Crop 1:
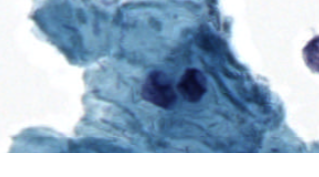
Papanicolaou-stained cervical cytology.
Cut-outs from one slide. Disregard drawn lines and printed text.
Finding: intermediate squamous cell(s)
Category: normal cellular component
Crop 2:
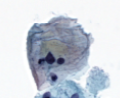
Finding: superficial squamous cell(s)
Category: normal cellular component
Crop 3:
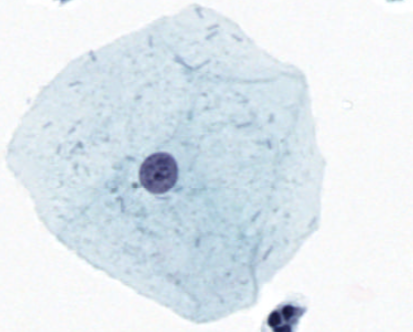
Finding: intermediate squamous cell(s)
Category: normal cellular component
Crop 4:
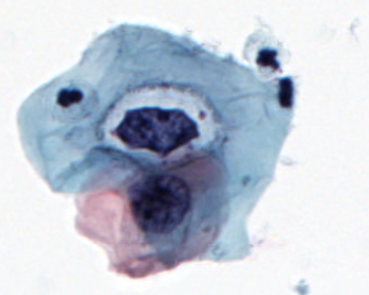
Finding: LSIL
Category: epithelial cell abnormality, squamous
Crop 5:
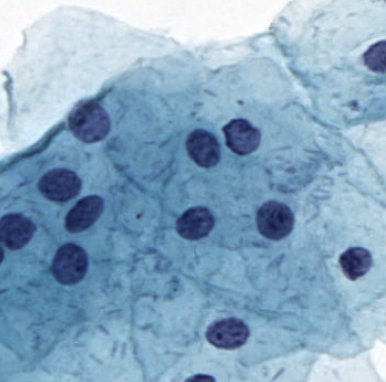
Finding: intermediate squamous cell(s)
Category: normal cellular component
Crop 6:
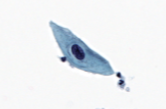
Finding: ASC-US
Category: epithelial cell abnormality, squamous
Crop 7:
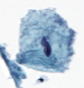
Finding: Gardnerella vaginalis (shift in flora suggestive of bacterial vaginosis)
Category: organism
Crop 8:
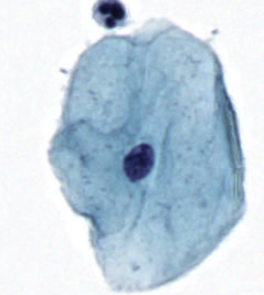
Finding: intermediate squamous cell(s)
Category: normal cellular component